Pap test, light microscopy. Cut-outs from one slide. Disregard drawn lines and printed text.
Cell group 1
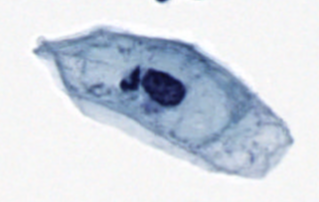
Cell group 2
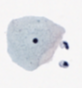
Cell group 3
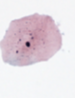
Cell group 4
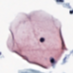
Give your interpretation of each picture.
Cell group 1: intermediate squamous cell(s)
Cell group 2: superficial squamous cell(s)
Cell group 3: superficial squamous cell(s)
Cell group 4: superficial squamous cell(s)